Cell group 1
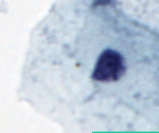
Cervical cytology, Papanicolaou stain.
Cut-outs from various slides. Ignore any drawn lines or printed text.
{"finding": "superficial squamous cell(s)", "category": "normal cellular component"}
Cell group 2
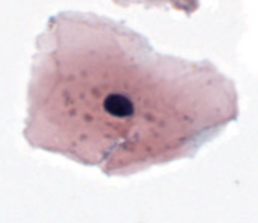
{"finding": "superficial squamous cell(s)", "category": "normal cellular component"}